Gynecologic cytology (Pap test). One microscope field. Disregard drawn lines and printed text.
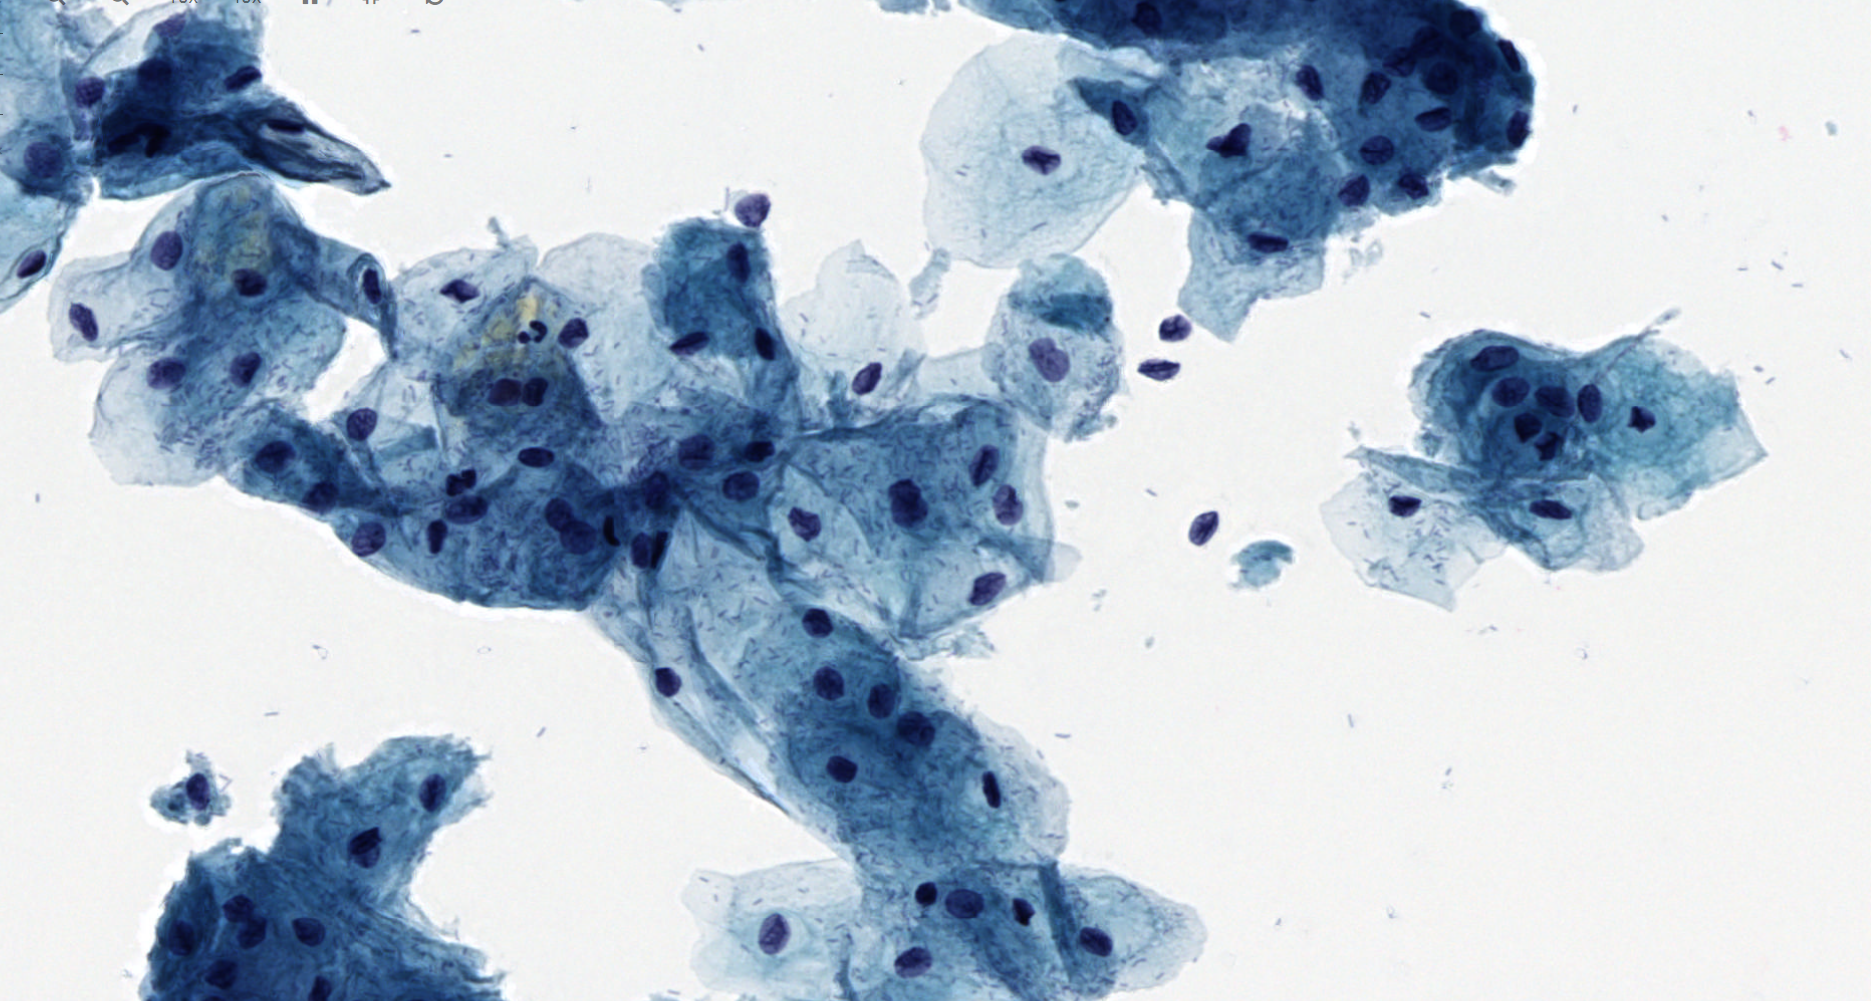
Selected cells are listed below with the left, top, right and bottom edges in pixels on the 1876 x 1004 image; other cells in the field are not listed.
- left=899, top=9, right=1194, bottom=308: intermediate squamous cell(s)
- left=1522, top=259, right=1747, bottom=572: fungal organisms morphologically consistent with Candida spp.